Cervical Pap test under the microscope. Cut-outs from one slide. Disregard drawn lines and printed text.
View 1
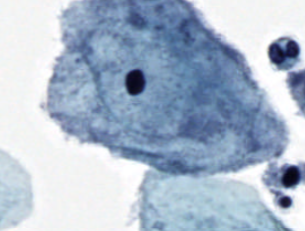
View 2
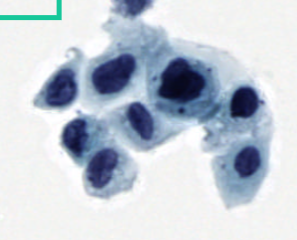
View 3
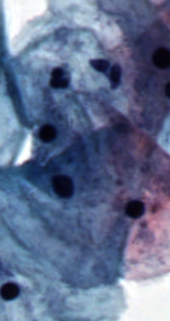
View 1: Gardnerella vaginalis
View 2: high-grade squamous intraepithelial lesion (HSIL)
View 3: superficial squamous cell(s)